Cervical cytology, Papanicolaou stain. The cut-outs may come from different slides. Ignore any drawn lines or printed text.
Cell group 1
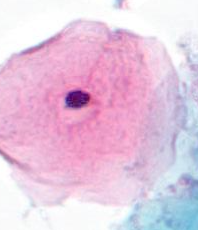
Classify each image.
Superficial squamous cell(s).
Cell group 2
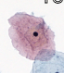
This shows superficial squamous cell(s).
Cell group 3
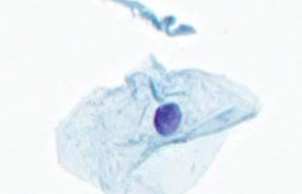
Seen here: low-grade squamous intraepithelial lesion (LSIL) (category: epithelial cell abnormality, squamous).
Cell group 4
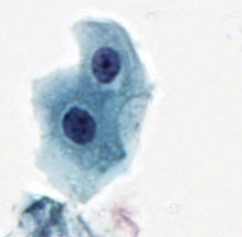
This shows squamous cell(s) with repair.
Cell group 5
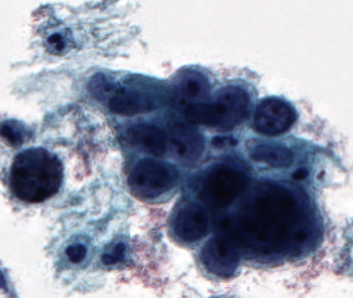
Adenocarcinoma, NOS. Category: epithelial cell abnormality, glandular.
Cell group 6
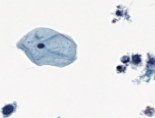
Superficial squamous cell(s).
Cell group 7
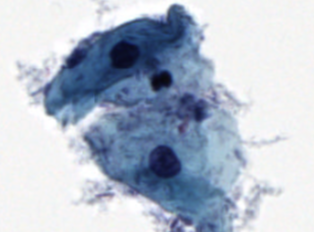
Interpretation: intermediate squamous cell(s).
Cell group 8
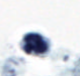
The finding here is neutrophil(s).